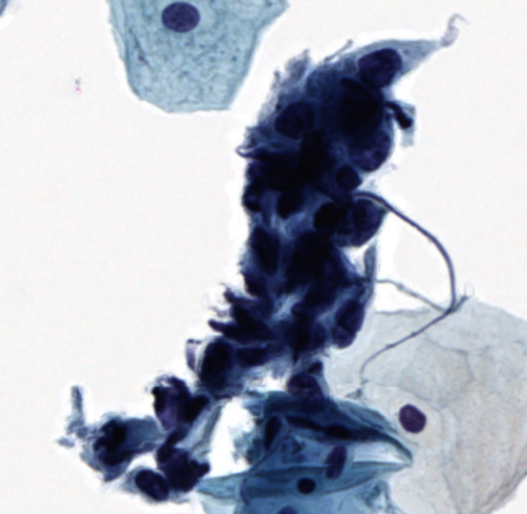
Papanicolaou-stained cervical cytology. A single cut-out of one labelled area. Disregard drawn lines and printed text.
Finding: ASC-US
Category: epithelial cell abnormality, squamous